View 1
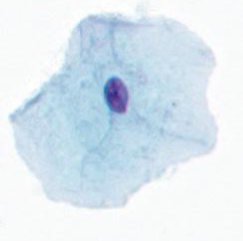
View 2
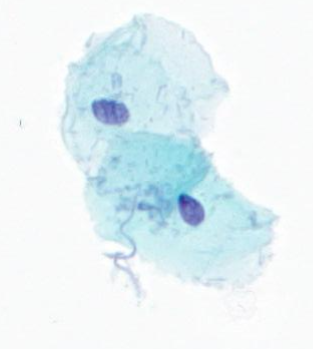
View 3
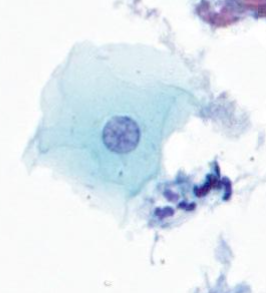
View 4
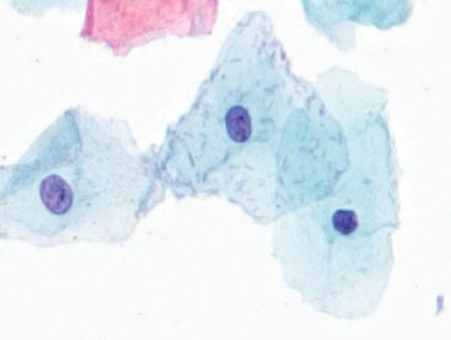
Papanicolaou-stained cervical cytology.
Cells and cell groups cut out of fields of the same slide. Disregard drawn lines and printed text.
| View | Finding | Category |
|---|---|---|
| 1 | intermediate squamous cell(s) | normal cellular component |
| 2 | intermediate squamous cell(s) | normal cellular component |
| 3 | intermediate squamous cell(s) | normal cellular component |
| 4 | intermediate squamous cell(s) | normal cellular component |